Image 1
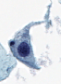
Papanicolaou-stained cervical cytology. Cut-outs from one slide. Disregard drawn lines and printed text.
{"finding": "LSIL", "category": "epithelial cell abnormality, squamous"}
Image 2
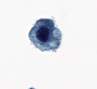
{"finding": "LSIL", "category": "epithelial cell abnormality, squamous"}
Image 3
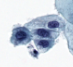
{"finding": "LSIL", "category": "epithelial cell abnormality, squamous"}
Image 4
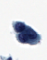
{"finding": "ASC-H", "category": "epithelial cell abnormality, squamous"}